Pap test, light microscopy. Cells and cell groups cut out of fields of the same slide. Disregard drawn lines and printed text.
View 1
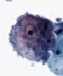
Finding: Gardnerella vaginalis
Category: organism
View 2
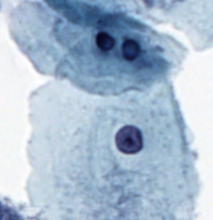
Finding: intermediate squamous cell(s)
Category: normal cellular component
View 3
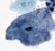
Finding: Gardnerella vaginalis
Category: organism